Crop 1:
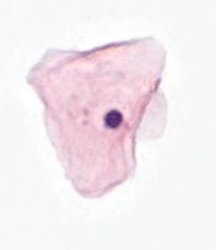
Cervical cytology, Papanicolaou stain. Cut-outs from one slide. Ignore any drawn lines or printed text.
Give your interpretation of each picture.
Read as superficial squamous cell(s).
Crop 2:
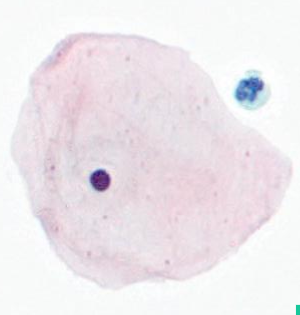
Superficial squamous cell(s). Category: normal cellular component.
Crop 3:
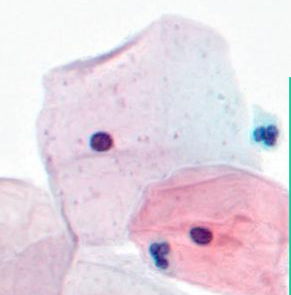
Seen here: superficial squamous cell(s) (category: normal cellular component).
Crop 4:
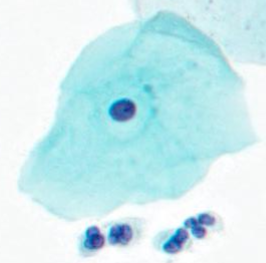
Superficial squamous cell(s).
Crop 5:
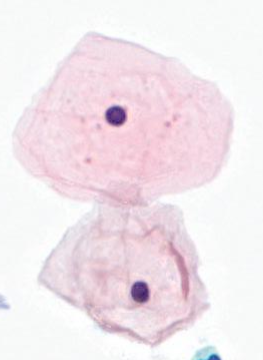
The finding here is superficial squamous cell(s).